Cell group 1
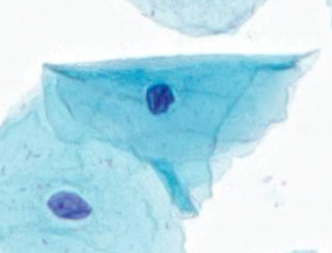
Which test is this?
Gynecologic cytology (Pap test).
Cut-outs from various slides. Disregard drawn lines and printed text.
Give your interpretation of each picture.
This shows intermediate squamous cell(s).
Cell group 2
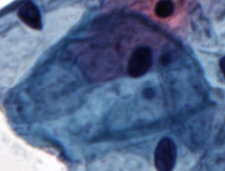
Interpretation: intermediate squamous cell(s).
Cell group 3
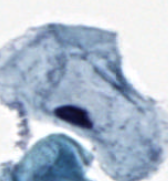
Read as superficial squamous cell(s).
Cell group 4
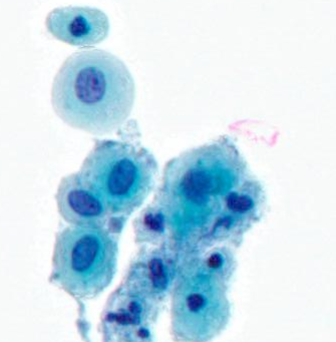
The finding here is parabasal cell(s).
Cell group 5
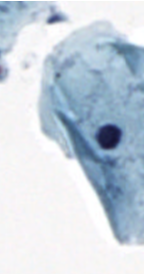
Seen here: superficial squamous cell(s) (category: normal cellular component).
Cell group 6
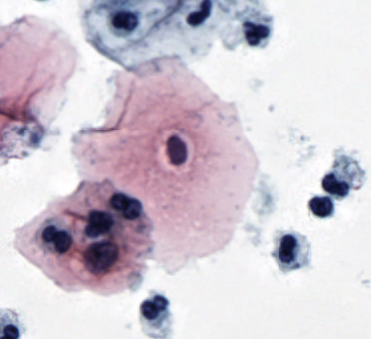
This shows squamous cell(s) with a perinuclear halo.
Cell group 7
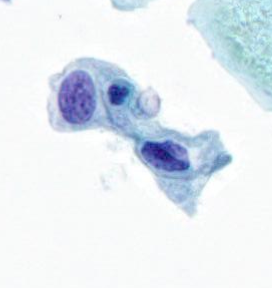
The finding here is LSIL.
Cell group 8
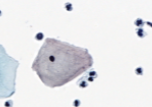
Seen here: superficial squamous cell(s) (category: normal cellular component).